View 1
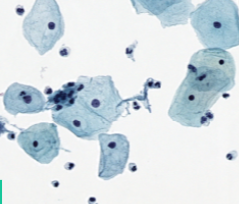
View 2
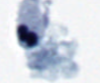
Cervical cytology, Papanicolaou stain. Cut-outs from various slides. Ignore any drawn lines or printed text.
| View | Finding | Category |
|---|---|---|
| 1 | intermediate squamous cell(s) | normal cellular component |
| 2 | polymorphonuclear neutrophil(s) | - |